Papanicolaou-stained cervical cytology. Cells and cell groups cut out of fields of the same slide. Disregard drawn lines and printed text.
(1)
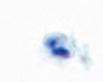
{"finding": "neutrophil(s)"}
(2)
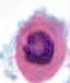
{"finding": "HSIL", "category": "epithelial cell abnormality, squamous"}
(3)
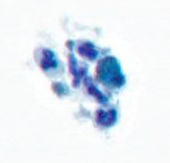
{"finding": "neutrophil(s)"}